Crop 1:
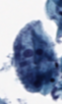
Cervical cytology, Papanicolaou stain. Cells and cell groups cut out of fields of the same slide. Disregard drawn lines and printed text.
Finding: Gardnerella vaginalis (shift in flora suggestive of bacterial vaginosis)
Category: organism
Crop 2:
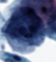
Finding: Gardnerella vaginalis (shift in flora suggestive of bacterial vaginosis)
Category: organism
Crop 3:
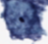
Finding: Gardnerella vaginalis (shift in flora suggestive of bacterial vaginosis)
Category: organism